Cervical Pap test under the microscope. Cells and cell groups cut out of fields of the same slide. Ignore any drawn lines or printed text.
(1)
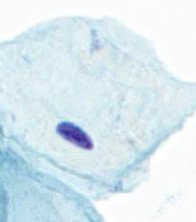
Finding: superficial squamous cell(s)
Category: normal cellular component
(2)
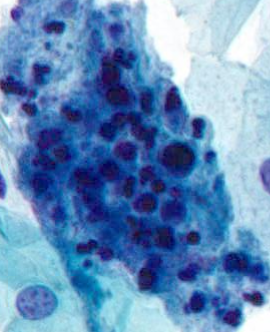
Finding: neutrophil(s)
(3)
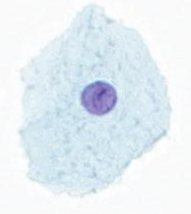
Finding: intermediate squamous cell(s)
Category: normal cellular component
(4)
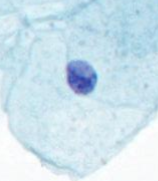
Finding: intermediate squamous cell(s)
Category: normal cellular component
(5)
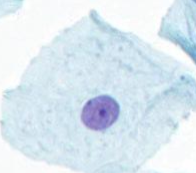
Finding: intermediate squamous cell(s)
Category: normal cellular component